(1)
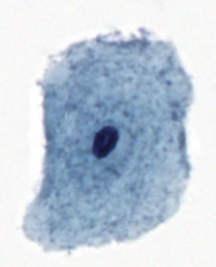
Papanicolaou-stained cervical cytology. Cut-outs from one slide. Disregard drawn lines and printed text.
Finding: superficial squamous cell(s)
Category: normal cellular component
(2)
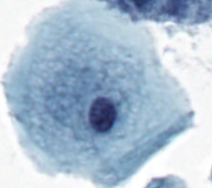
Finding: intermediate squamous cell(s)
Category: normal cellular component
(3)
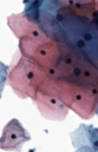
Finding: superficial squamous cell(s)
Category: normal cellular component
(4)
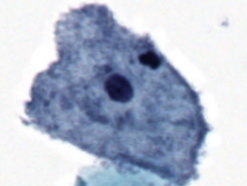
Finding: shift in flora suggestive of bacterial vaginosis
Category: organism
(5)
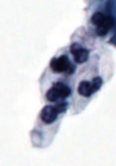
Finding: neutrophil(s)
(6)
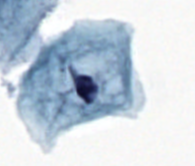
Finding: intermediate squamous cell(s)
Category: normal cellular component